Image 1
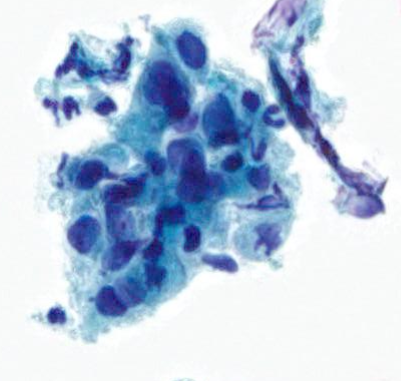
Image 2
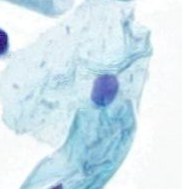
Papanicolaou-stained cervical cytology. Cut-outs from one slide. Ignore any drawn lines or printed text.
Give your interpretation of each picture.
Image 1: atypical endocervical cells, favor neoplastic
Image 2: intermediate squamous cell(s)